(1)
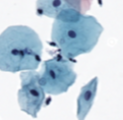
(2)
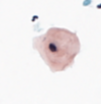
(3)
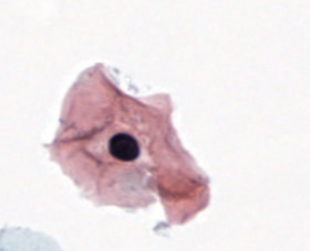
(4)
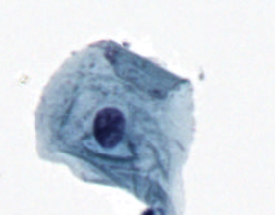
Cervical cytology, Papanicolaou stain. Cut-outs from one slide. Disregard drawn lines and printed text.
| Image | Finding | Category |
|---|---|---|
| 1 | intermediate squamous cell(s) | normal cellular component |
| 2 | superficial squamous cell(s) | normal cellular component |
| 3 | superficial squamous cell(s) | normal cellular component |
| 4 | intermediate squamous cell(s) | normal cellular component |